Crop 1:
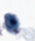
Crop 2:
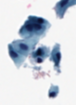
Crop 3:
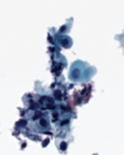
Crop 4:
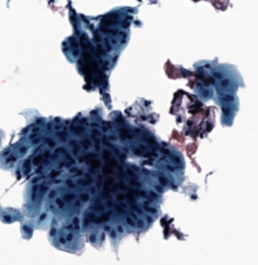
Cervical cytology, Papanicolaou stain.
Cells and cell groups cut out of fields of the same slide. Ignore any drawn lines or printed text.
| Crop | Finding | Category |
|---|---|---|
| 1 | squamous metaplasia | non-neoplastic finding |
| 2 | squamous metaplasia | non-neoplastic finding |
| 3 | squamous metaplasia | non-neoplastic finding |
| 4 | squamous metaplasia | non-neoplastic finding |